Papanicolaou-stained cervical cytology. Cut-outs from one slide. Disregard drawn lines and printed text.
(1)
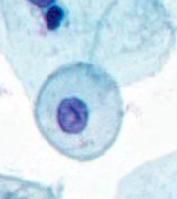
{"finding": "parabasal cell(s)", "category": "normal cellular component"}
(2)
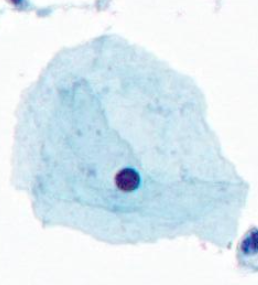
{"finding": "superficial squamous cell(s)", "category": "normal cellular component"}
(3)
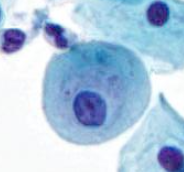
{"finding": "squamous metaplasia", "category": "non-neoplastic finding"}
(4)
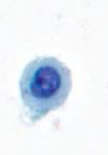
{"finding": "parabasal cell(s)", "category": "normal cellular component"}
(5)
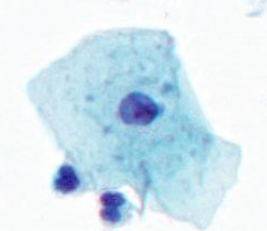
{"finding": "intermediate squamous cell(s)", "category": "normal cellular component"}